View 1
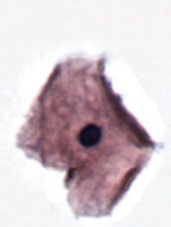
Papanicolaou-stained cervical cytology.
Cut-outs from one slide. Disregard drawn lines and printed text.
Finding: superficial squamous cell(s)
Category: normal cellular component
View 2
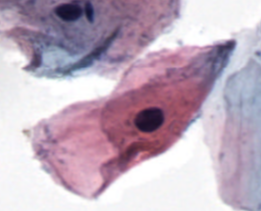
Finding: superficial squamous cell(s)
Category: normal cellular component
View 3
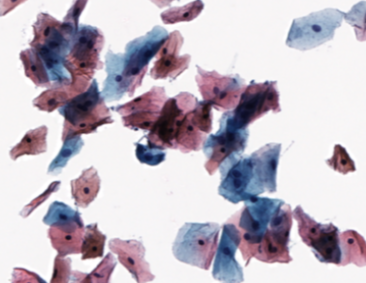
Finding: Candida spp.
Category: organism
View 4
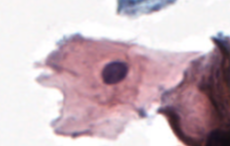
Finding: superficial squamous cell(s)
Category: normal cellular component
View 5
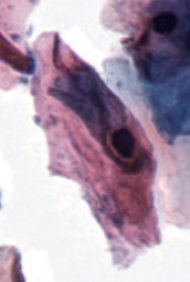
Finding: superficial squamous cell(s)
Category: normal cellular component
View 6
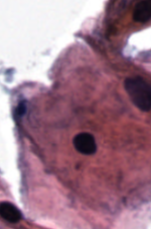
Finding: superficial squamous cell(s)
Category: normal cellular component